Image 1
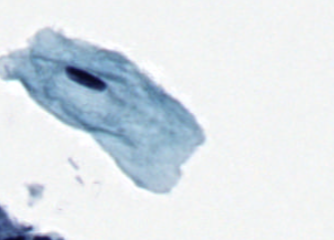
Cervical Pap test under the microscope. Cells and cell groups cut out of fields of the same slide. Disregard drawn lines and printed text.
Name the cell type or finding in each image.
Interpretation: superficial squamous cell(s).
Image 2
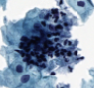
Interpretation: polymorphonuclear neutrophil(s).
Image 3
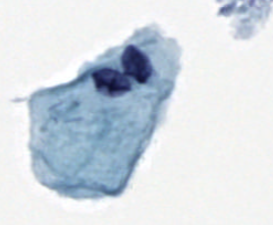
Interpretation: intermediate squamous cell(s).
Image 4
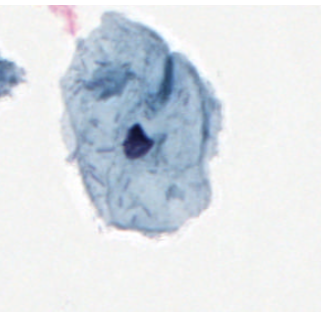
Seen here: intermediate squamous cell(s) (category: normal cellular component).
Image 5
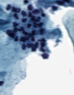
Interpretation: polymorphonuclear neutrophil(s).
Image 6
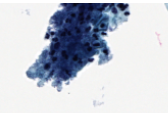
Polymorphonuclear neutrophil(s).
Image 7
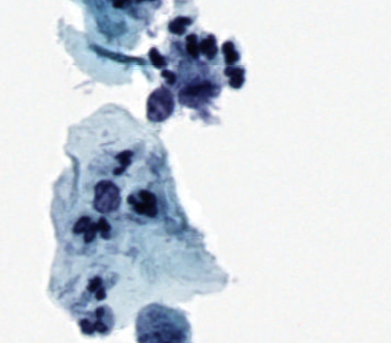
The finding here is polymorphonuclear neutrophil(s).
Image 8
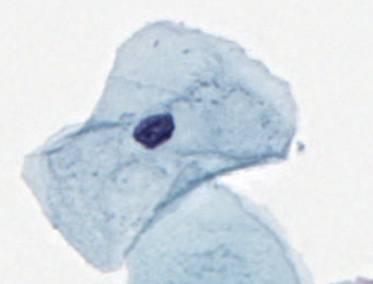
This shows intermediate squamous cell(s).